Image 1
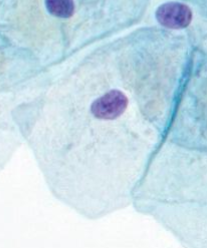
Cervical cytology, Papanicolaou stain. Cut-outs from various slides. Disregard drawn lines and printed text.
Interpretation: intermediate squamous cell(s).
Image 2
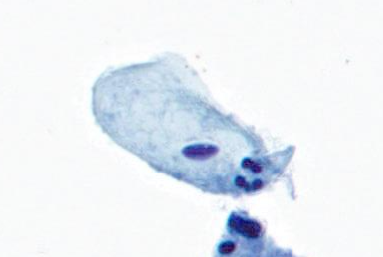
Intermediate squamous cell(s). Category: normal cellular component.